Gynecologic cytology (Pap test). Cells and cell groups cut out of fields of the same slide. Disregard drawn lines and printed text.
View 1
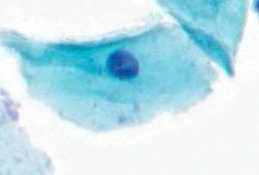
This shows intermediate squamous cell(s).
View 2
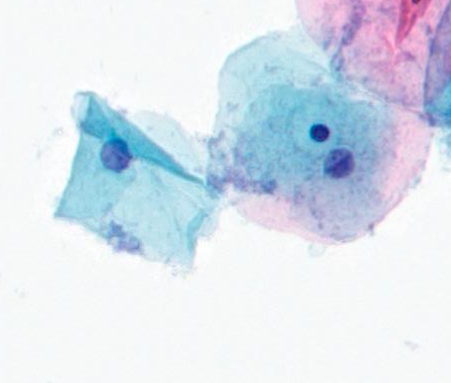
Seen here: intermediate squamous cell(s) (category: normal cellular component).
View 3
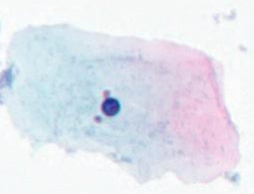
The finding here is superficial squamous cell(s).